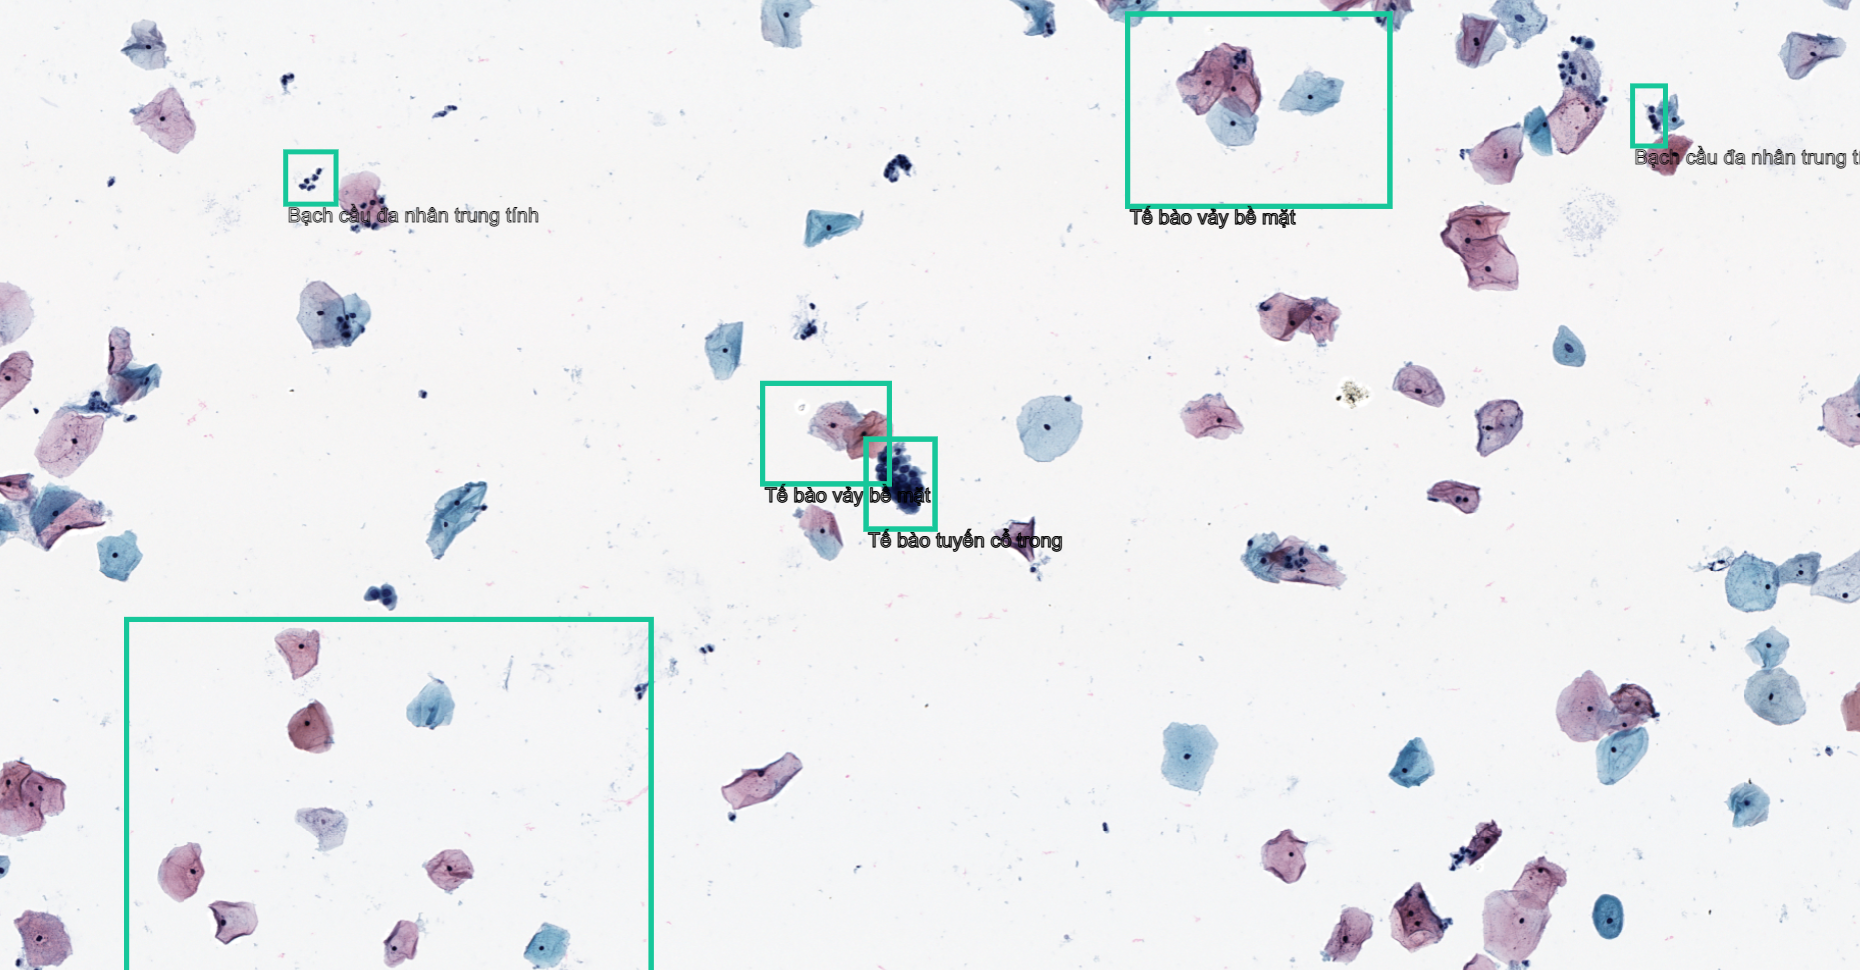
Papanicolaou-stained cervical cytology.
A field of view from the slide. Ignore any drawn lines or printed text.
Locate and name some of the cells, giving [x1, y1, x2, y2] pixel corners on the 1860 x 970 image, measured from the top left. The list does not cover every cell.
1. Superficial squamous cell(s): [127, 619, 651, 970]
2. Polymorphonuclear neutrophil(s): [286, 152, 336, 204]
3. Polymorphonuclear neutrophil(s): [382, 66, 489, 158]
4. Polymorphonuclear neutrophil(s): [680, 609, 756, 690]
5. Endocervical cell(s): [866, 439, 935, 529]
6. Superficial squamous cell(s): [1128, 14, 1390, 206]
7. Polymorphonuclear neutrophil(s): [1633, 86, 1665, 146]